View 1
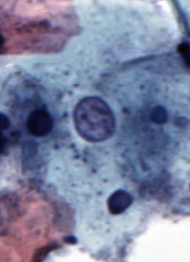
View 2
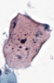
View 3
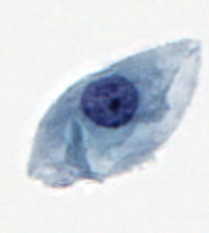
Papanicolaou-stained cervical cytology.
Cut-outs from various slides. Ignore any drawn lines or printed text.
View 1: ASC-US
View 2: superficial squamous cell(s)
View 3: squamous cell(s) with repair